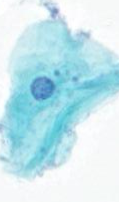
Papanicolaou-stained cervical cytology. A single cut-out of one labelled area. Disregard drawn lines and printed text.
This shows intermediate squamous cell(s).